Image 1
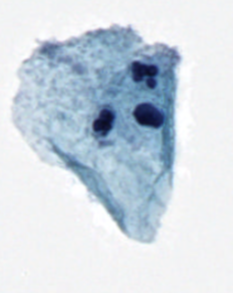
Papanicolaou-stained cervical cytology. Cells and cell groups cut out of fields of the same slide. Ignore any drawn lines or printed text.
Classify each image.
The finding here is superficial squamous cell(s).
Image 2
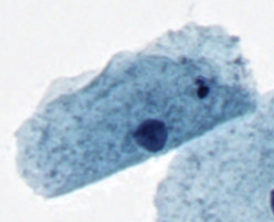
Intermediate squamous cell(s). Category: normal cellular component.
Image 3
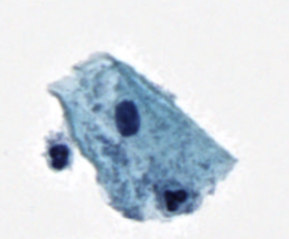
Read as intermediate squamous cell(s).
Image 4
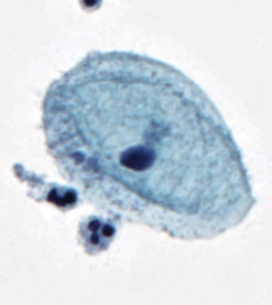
The finding here is intermediate squamous cell(s).